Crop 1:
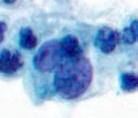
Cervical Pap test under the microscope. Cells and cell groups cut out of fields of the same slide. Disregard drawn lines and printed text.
{"finding": "ASC-H", "category": "epithelial cell abnormality, squamous"}
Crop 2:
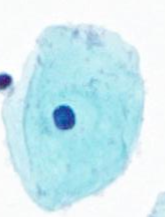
{"finding": "intermediate squamous cell(s)", "category": "normal cellular component"}